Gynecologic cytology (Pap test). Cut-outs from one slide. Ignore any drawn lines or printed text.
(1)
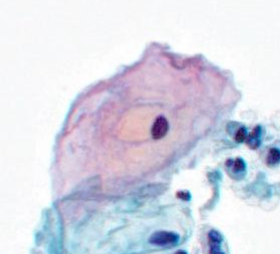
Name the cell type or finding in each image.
This shows superficial squamous cell(s).
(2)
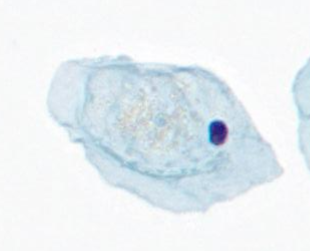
Read as superficial squamous cell(s).
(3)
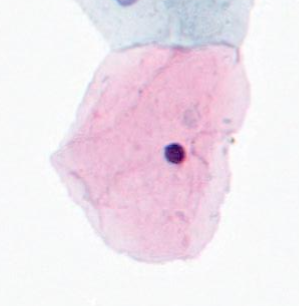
This shows superficial squamous cell(s).